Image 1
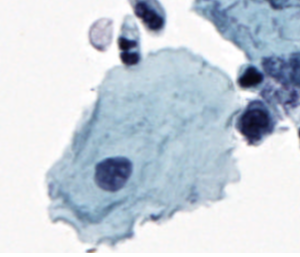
Papanicolaou-stained cervical cytology.
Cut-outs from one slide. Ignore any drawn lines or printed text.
Intermediate squamous cell(s).
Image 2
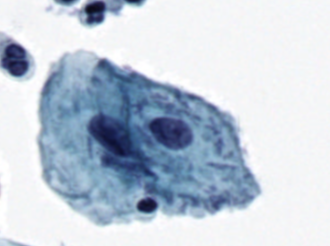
Interpretation: intermediate squamous cell(s).
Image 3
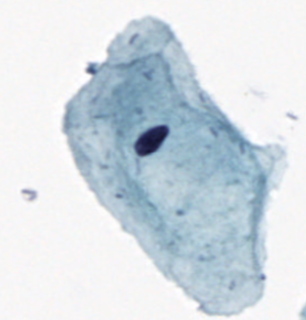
Superficial squamous cell(s). Category: normal cellular component.
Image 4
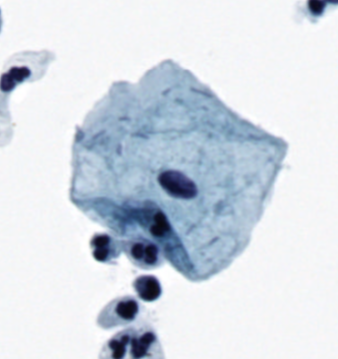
Interpretation: intermediate squamous cell(s).